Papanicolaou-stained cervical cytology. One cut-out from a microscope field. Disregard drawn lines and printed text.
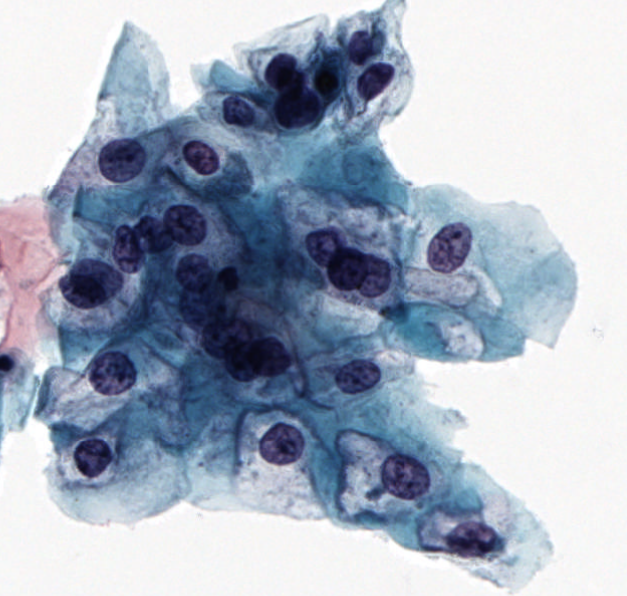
The finding here is LSIL.